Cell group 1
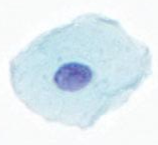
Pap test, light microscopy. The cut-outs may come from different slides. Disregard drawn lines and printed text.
Finding: intermediate squamous cell(s)
Category: normal cellular component
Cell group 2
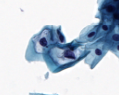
Finding: low-grade squamous intraepithelial lesion (LSIL)
Category: epithelial cell abnormality, squamous
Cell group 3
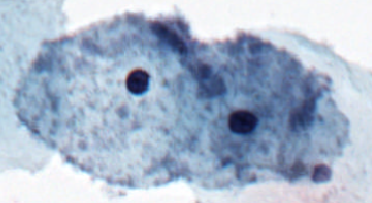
Finding: shift in flora suggestive of bacterial vaginosis
Category: organism
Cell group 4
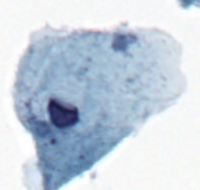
Finding: intermediate squamous cell(s)
Category: normal cellular component
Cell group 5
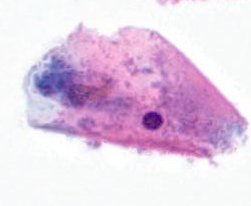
Finding: shift in flora suggestive of bacterial vaginosis
Category: organism
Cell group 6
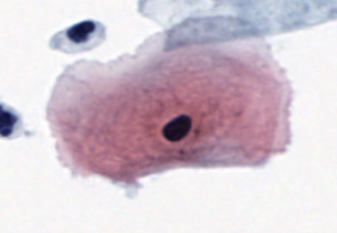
Finding: superficial squamous cell(s)
Category: normal cellular component
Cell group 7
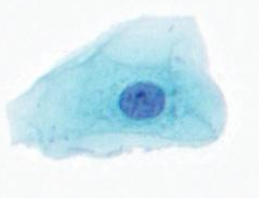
Finding: intermediate squamous cell(s)
Category: normal cellular component
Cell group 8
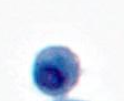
Finding: squamous metaplasia
Category: non-neoplastic finding